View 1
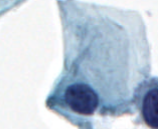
Papanicolaou-stained cervical cytology.
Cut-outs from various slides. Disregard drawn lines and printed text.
Finding: intermediate squamous cell(s)
Category: normal cellular component
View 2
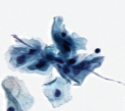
Finding: fungal organisms morphologically consistent with Candida spp.
Category: organism
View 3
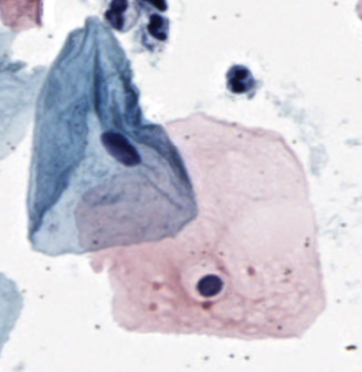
Finding: superficial squamous cell(s)
Category: normal cellular component